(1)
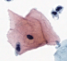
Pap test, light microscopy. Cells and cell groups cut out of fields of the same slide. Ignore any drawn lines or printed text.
Superficial squamous cell(s).
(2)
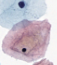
Seen here: superficial squamous cell(s) (category: normal cellular component).
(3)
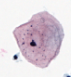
This shows superficial squamous cell(s).
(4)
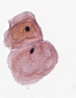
Superficial squamous cell(s).
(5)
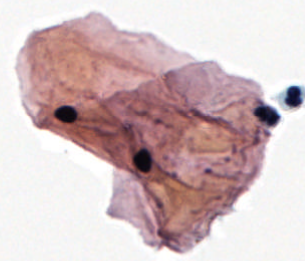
The finding here is superficial squamous cell(s).